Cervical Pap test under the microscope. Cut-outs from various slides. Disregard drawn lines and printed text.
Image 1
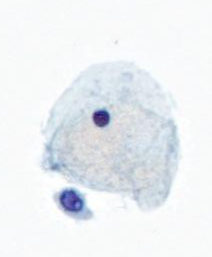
{"finding": "superficial squamous cell(s)", "category": "normal cellular component"}
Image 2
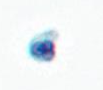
{"finding": "neutrophil(s)"}
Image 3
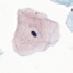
{"finding": "superficial squamous cell(s)", "category": "normal cellular component"}